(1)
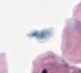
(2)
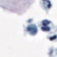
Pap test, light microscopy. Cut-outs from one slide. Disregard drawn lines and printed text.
Image 1: Trichomonas vaginalis
Image 2: Trichomonas vaginalis